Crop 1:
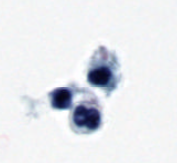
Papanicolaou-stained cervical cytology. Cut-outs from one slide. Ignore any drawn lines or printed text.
Neutrophil(s).
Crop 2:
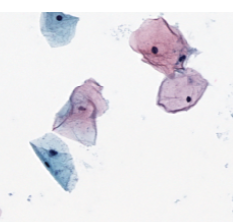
Seen here: superficial squamous cell(s) (category: normal cellular component).
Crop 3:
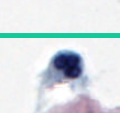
Read as neutrophil(s).